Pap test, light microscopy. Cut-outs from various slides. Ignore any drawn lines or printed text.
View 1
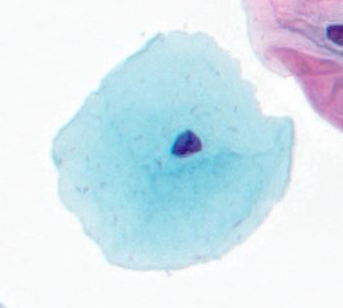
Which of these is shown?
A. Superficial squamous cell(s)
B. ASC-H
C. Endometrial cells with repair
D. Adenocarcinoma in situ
A. Superficial squamous cell(s)
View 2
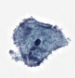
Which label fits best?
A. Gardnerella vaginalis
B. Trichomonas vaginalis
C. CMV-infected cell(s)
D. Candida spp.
A. Gardnerella vaginalis
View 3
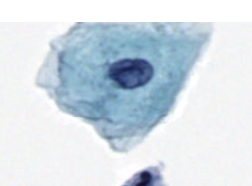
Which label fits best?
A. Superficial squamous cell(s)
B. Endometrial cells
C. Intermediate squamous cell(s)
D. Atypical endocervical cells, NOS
C. Intermediate squamous cell(s)